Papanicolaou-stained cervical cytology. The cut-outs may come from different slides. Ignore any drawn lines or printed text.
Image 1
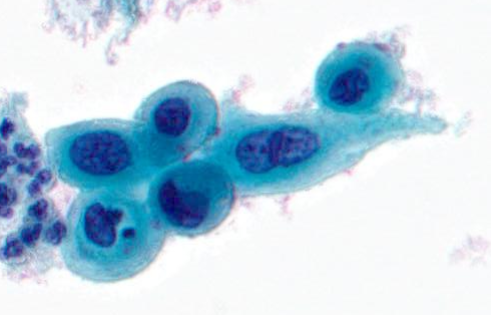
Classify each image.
Interpretation: ASC-H.
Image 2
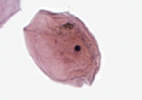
The finding here is superficial squamous cell(s).
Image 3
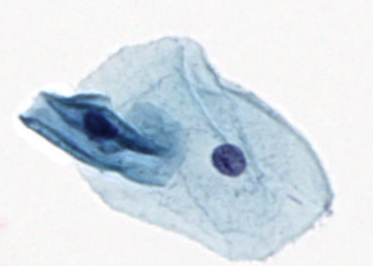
The finding here is intermediate squamous cell(s).
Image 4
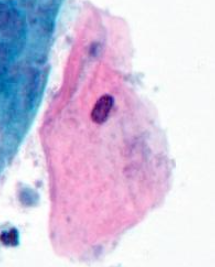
Read as superficial squamous cell(s).
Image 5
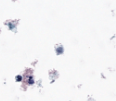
Trichomonas vaginalis.